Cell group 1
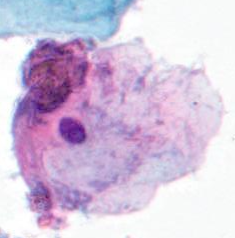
Pap test, light microscopy.
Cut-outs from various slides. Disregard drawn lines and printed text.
{"finding": "superficial squamous cell(s)", "category": "normal cellular component"}
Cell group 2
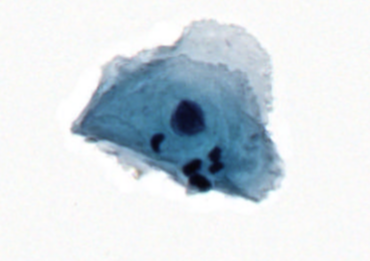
{"finding": "intermediate squamous cell(s)", "category": "normal cellular component"}